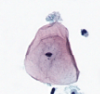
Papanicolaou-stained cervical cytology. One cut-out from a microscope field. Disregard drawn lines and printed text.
Seen here: superficial squamous cell(s) (category: normal cellular component).